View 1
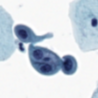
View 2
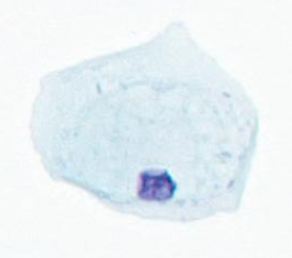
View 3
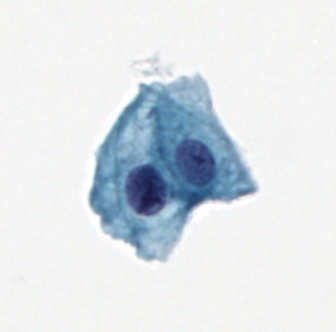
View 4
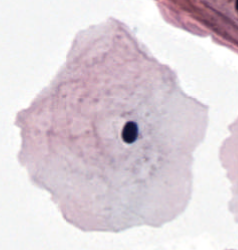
Gynecologic cytology (Pap test).
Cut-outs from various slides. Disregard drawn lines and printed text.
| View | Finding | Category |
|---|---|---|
| 1 | squamous metaplasia | non-neoplastic finding |
| 2 | superficial squamous cell(s) | normal cellular component |
| 3 | atypical squamous cells of undetermined significance (ASC-US) | epithelial cell abnormality, squamous |
| 4 | superficial squamous cell(s) | normal cellular component |